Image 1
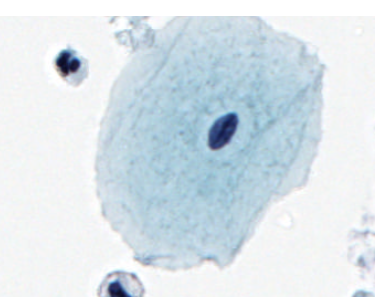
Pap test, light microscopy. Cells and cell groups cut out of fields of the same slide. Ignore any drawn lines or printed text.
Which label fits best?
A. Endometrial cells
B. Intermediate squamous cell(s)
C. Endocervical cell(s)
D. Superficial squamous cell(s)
D. Superficial squamous cell(s)
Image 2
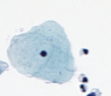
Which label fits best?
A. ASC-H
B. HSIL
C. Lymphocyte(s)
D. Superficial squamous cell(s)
D. Superficial squamous cell(s)